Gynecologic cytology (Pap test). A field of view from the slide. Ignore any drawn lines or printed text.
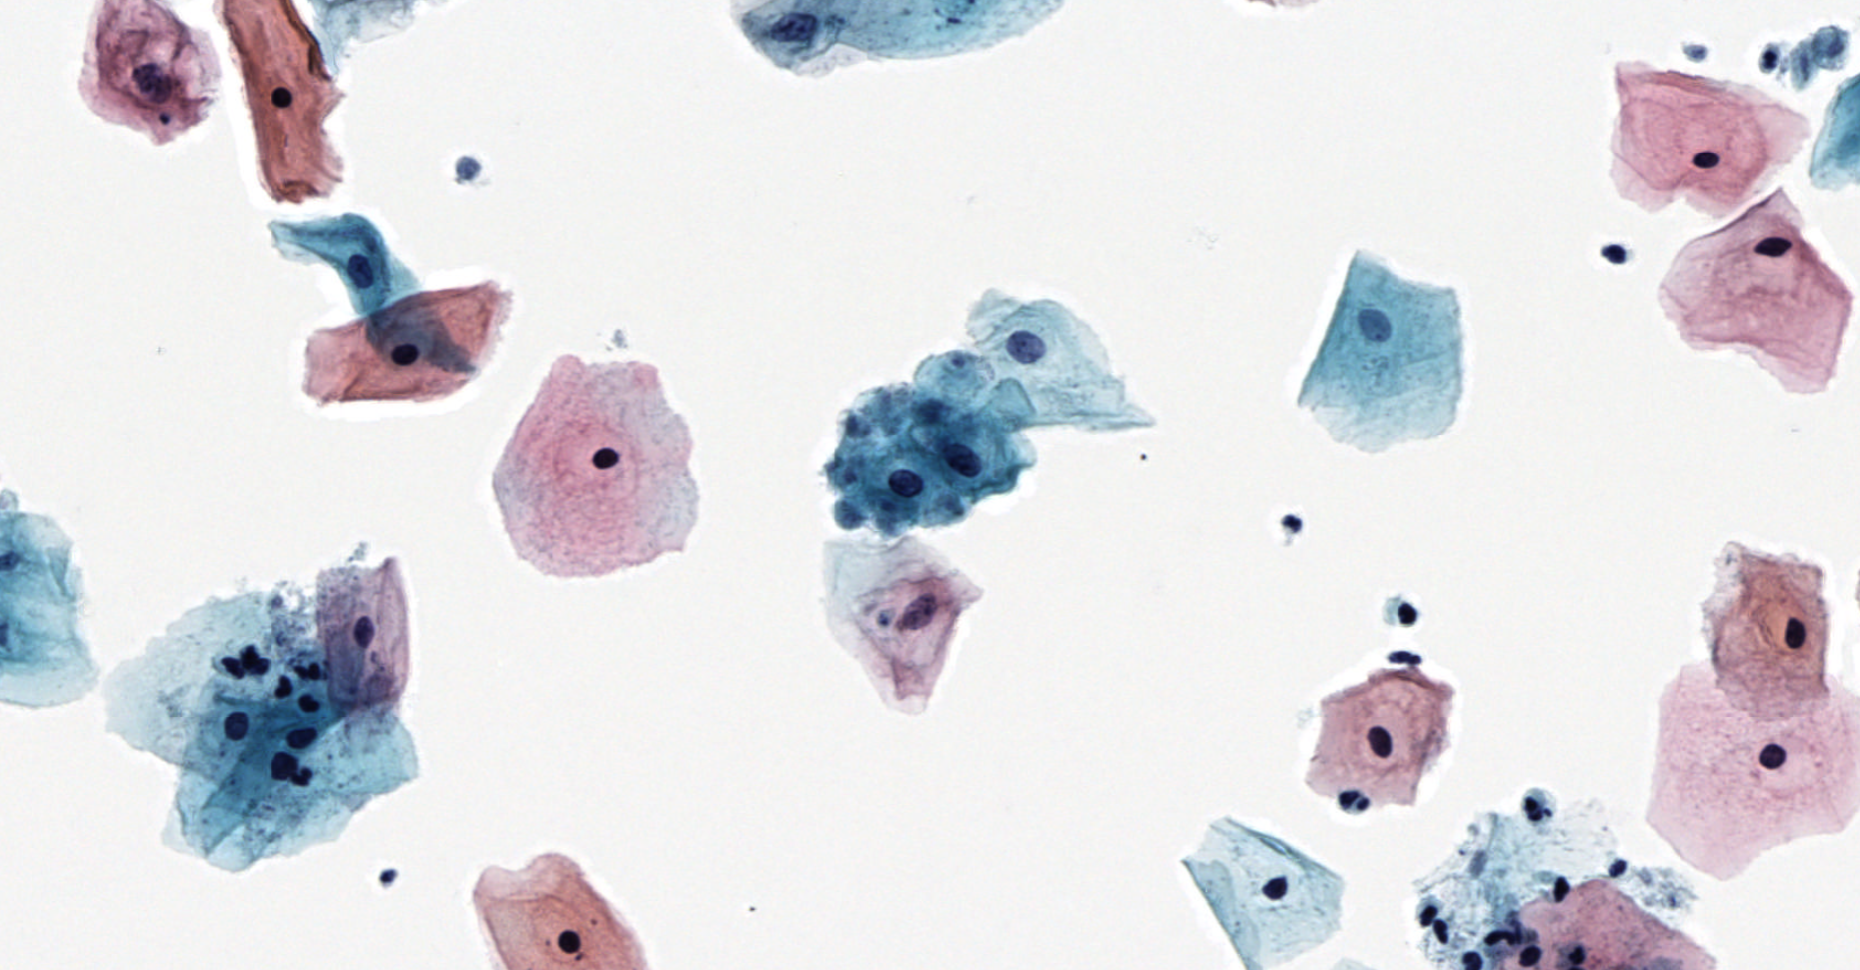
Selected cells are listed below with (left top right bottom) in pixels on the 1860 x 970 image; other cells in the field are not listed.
Superficial squamous cell(s) at (430 298 774 626)
Intermediate squamous cell(s) at (778 271 1183 617)
Superficial squamous cell(s) at (1563 40 1830 230)
Superficial squamous cell(s) at (1686 545 1860 735)